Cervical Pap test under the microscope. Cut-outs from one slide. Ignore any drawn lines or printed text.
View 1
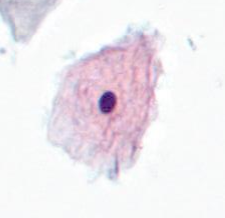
Superficial squamous cell(s).
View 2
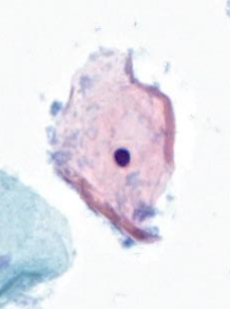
Interpretation: superficial squamous cell(s).
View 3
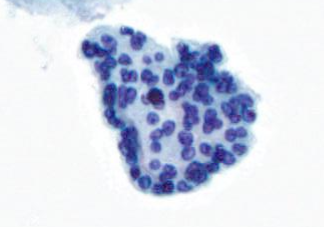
Read as neutrophil(s).
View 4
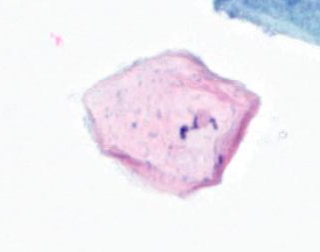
Superficial squamous cell(s). Category: normal cellular component.
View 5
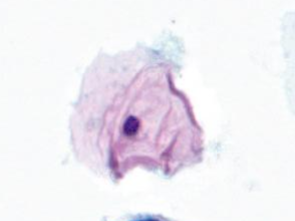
Interpretation: superficial squamous cell(s).
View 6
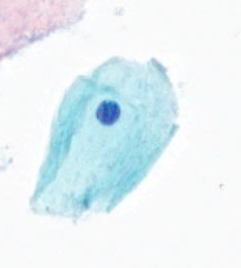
Interpretation: superficial squamous cell(s).